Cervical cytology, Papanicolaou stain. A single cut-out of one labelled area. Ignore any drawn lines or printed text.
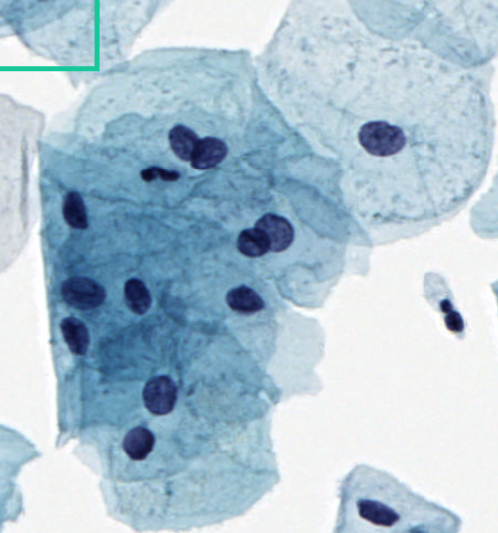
This shows intermediate squamous cell(s).